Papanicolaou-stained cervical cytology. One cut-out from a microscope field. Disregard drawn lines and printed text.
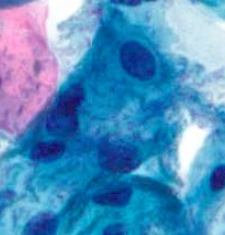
This shows atypical squamous cells of undetermined significance (ASC-US).